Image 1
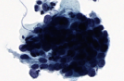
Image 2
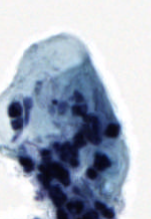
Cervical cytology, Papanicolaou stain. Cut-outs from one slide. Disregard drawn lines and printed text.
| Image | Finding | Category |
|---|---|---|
| 1 | high-grade squamous intraepithelial lesion (HSIL) | epithelial cell abnormality, squamous |
| 2 | intermediate squamous cell(s) | normal cellular component |